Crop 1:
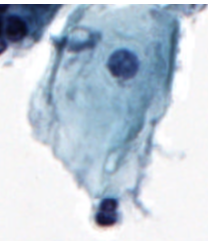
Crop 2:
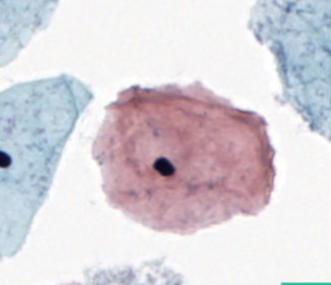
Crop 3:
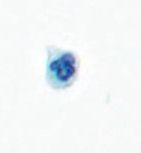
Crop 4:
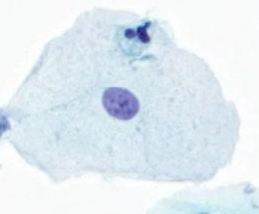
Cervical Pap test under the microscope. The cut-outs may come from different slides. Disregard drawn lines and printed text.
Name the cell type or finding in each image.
Crop 1: superficial squamous cell(s)
Crop 2: superficial squamous cell(s)
Crop 3: polymorphonuclear neutrophil(s)
Crop 4: intermediate squamous cell(s)